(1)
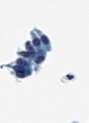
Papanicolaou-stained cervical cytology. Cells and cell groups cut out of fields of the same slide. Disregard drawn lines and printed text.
Read as endocervical glandular cell(s).
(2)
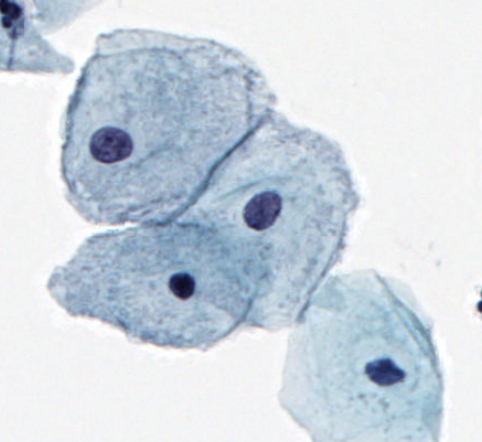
This shows intermediate squamous cell(s).
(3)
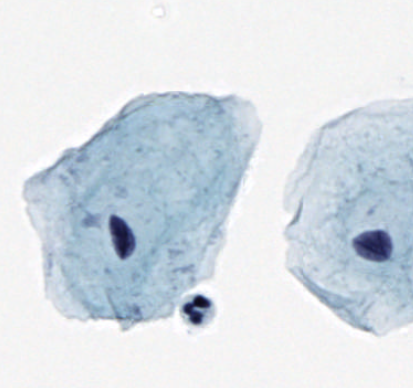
Read as intermediate squamous cell(s).
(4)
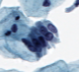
This shows endocervical glandular cell(s).